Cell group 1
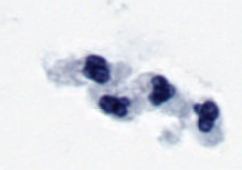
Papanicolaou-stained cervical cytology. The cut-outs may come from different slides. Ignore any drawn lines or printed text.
Polymorphonuclear neutrophil(s).
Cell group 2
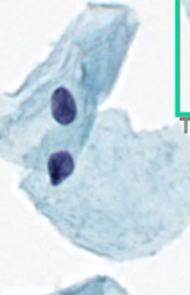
Intermediate squamous cell(s). Category: normal cellular component.
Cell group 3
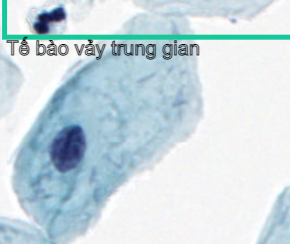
Interpretation: intermediate squamous cell(s).
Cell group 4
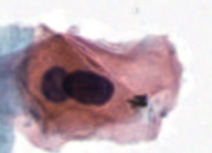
Seen here: ASC-US (category: epithelial cell abnormality, squamous).
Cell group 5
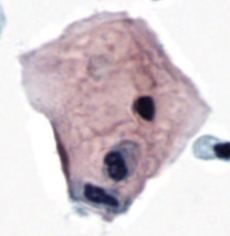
This shows superficial squamous cell(s).
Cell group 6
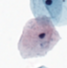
Superficial squamous cell(s).
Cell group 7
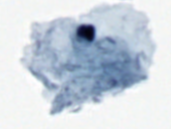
Read as intermediate squamous cell(s).
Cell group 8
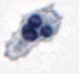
Interpretation: polymorphonuclear neutrophil(s).